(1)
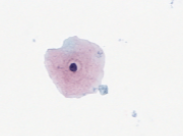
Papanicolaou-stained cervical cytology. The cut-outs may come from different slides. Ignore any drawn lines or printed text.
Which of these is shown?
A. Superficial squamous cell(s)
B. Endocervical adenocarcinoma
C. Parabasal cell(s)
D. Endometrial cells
A. Superficial squamous cell(s)
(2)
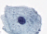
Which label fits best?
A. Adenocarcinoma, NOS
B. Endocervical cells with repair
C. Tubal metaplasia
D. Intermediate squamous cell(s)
D. Intermediate squamous cell(s)